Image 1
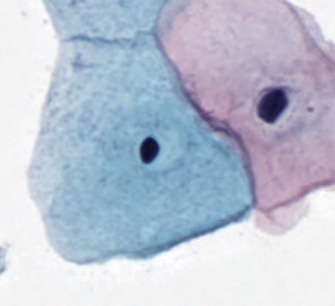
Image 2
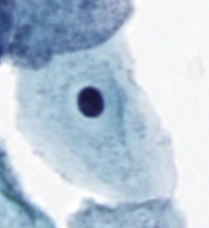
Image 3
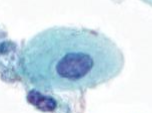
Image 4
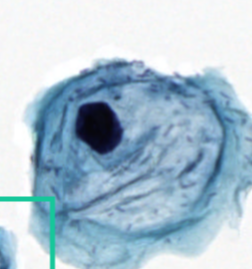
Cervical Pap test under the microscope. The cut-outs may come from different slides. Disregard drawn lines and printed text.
Image 1: superficial squamous cell(s)
Image 2: superficial squamous cell(s)
Image 3: squamous metaplasia
Image 4: atypical squamous cells of undetermined significance (ASC-US)